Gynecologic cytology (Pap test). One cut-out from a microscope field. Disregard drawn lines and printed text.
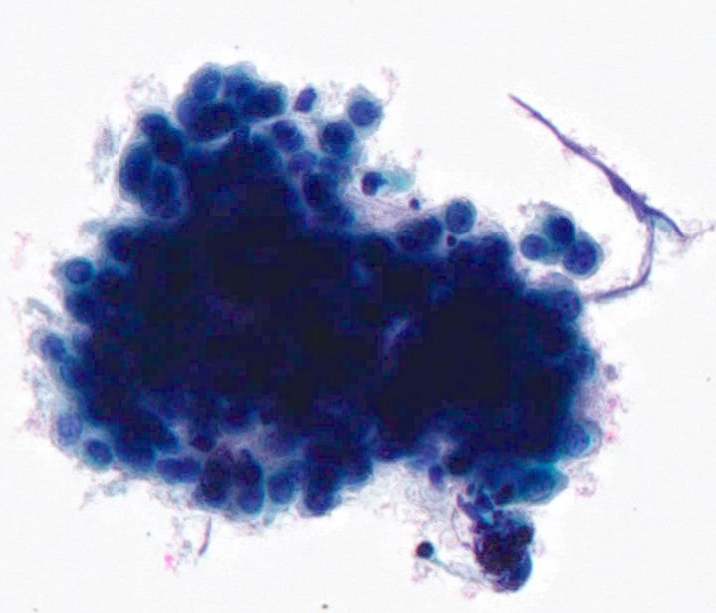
Seen here: high-grade squamous intraepithelial lesion (HSIL) (category: epithelial cell abnormality, squamous).